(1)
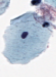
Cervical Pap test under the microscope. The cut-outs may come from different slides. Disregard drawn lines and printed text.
This shows intermediate squamous cell(s).
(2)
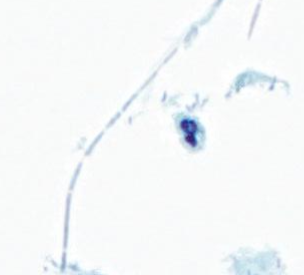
Fungal organisms morphologically consistent with Candida spp. Category: organism.
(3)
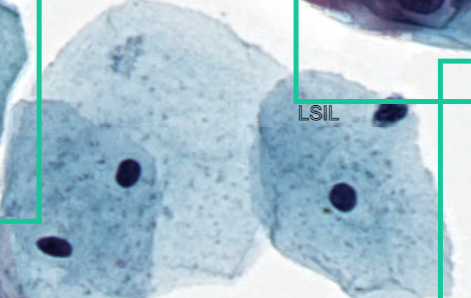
Interpretation: intermediate squamous cell(s).
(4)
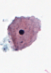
Read as superficial squamous cell(s).
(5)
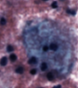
The finding here is shift in flora suggestive of bacterial vaginosis.
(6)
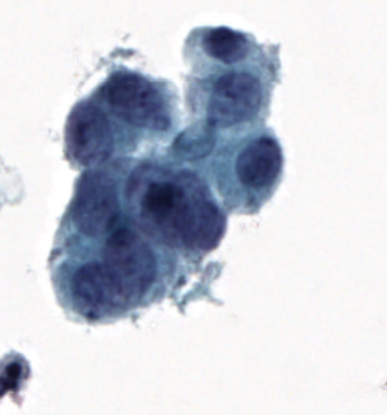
Read as squamous metaplasia.